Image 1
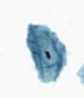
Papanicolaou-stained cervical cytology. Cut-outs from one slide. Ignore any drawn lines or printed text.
Read as Gardnerella vaginalis.
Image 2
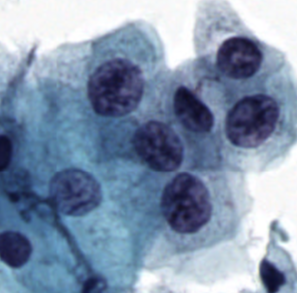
Seen here: ASC-H (category: epithelial cell abnormality, squamous).
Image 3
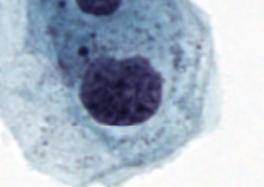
The finding here is LSIL.
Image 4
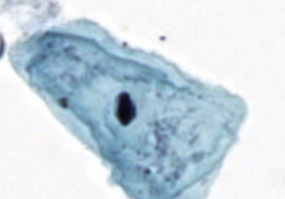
Read as superficial squamous cell(s).
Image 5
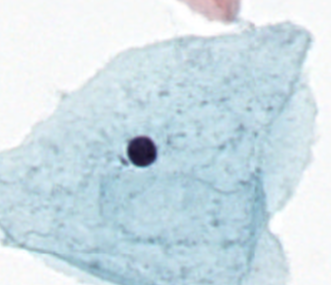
This shows superficial squamous cell(s).